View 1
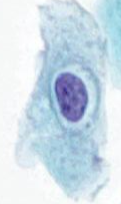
Pap test, light microscopy.
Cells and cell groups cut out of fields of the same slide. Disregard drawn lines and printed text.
The finding here is intermediate squamous cell(s).
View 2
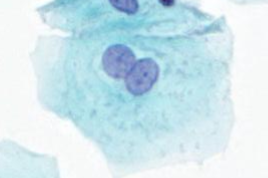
Seen here: intermediate squamous cell(s) (category: normal cellular component).
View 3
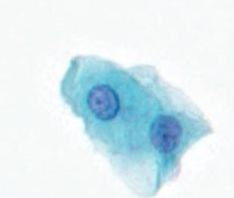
Squamous metaplasia. Category: non-neoplastic finding.
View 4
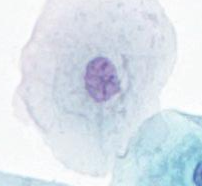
The finding here is intermediate squamous cell(s).
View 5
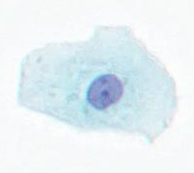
Read as intermediate squamous cell(s).
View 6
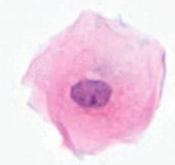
Keratotic change. Category: non-neoplastic finding.